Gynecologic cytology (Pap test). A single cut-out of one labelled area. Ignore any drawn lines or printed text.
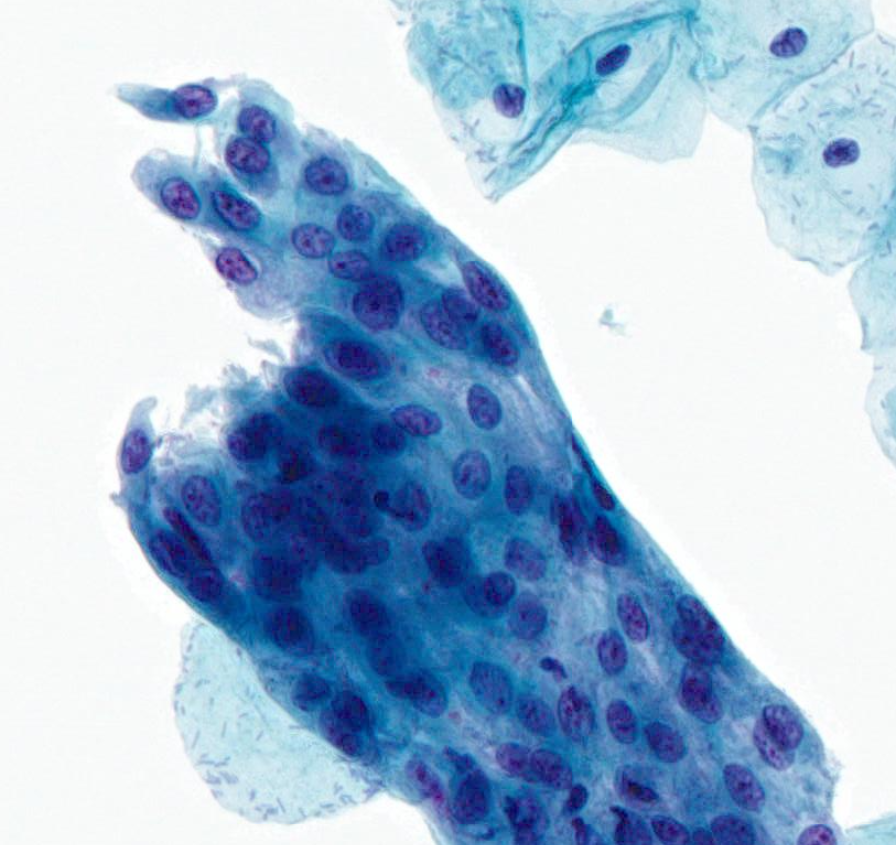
Squamous metaplasia.